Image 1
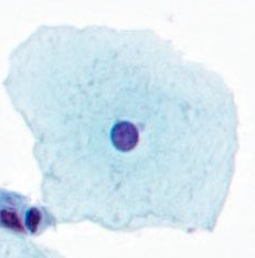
Cervical cytology, Papanicolaou stain.
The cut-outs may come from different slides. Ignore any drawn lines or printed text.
This shows superficial squamous cell(s).
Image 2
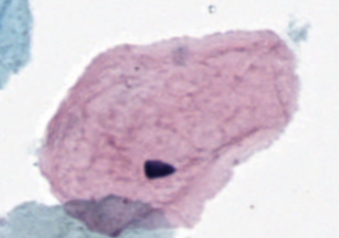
Superficial squamous cell(s).
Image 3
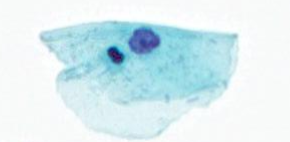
Read as intermediate squamous cell(s).
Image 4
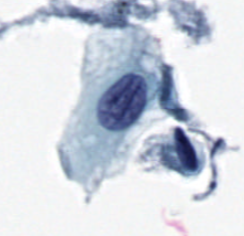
Atypical squamous cells of undetermined significance (ASC-US).
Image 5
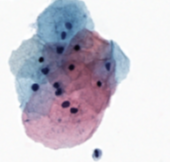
Read as superficial squamous cell(s).
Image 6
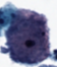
This shows shift in flora suggestive of bacterial vaginosis.
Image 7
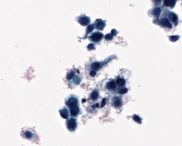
Read as high-grade squamous intraepithelial lesion (HSIL).
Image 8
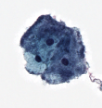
The finding here is shift in flora suggestive of bacterial vaginosis.